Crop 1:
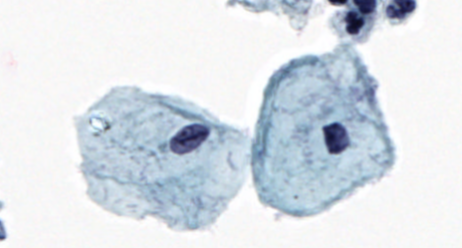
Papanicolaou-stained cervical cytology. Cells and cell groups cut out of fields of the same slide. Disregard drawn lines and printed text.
Seen here: intermediate squamous cell(s) (category: normal cellular component).
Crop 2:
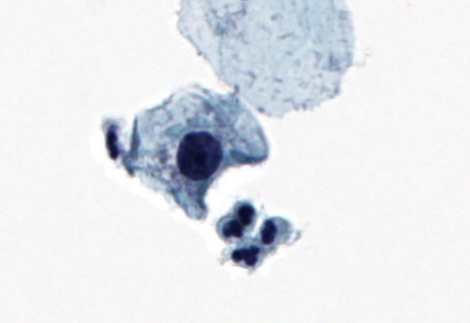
Interpretation: atypical squamous cells of undetermined significance (ASC-US).
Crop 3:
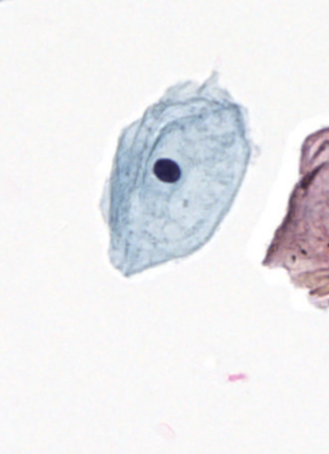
This shows intermediate squamous cell(s).
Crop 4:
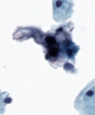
This shows LSIL.
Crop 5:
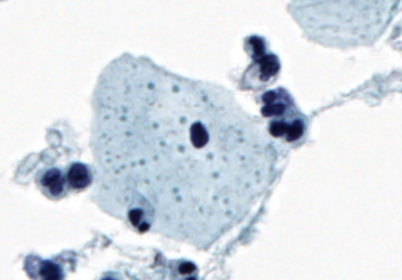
Interpretation: superficial squamous cell(s).
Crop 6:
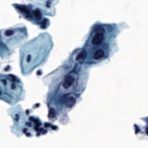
Interpretation: LSIL.
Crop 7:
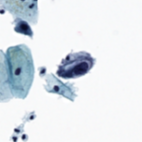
Read as LSIL.
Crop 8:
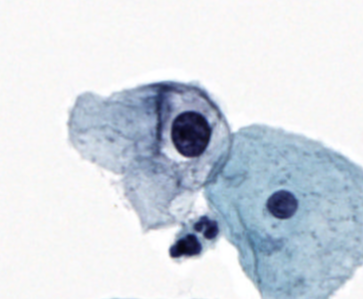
The finding here is LSIL.